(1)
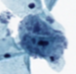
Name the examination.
Papanicolaou-stained cervical cytology.
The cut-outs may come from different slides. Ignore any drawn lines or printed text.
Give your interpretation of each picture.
Interpretation: Gardnerella vaginalis.
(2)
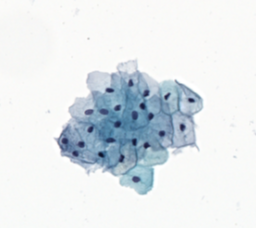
The finding here is intermediate squamous cell(s).
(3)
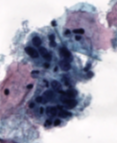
The finding here is adenocarcinoma in situ.
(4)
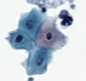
Read as squamous metaplasia.
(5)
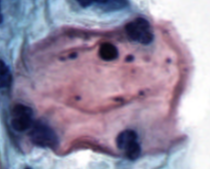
Seen here: superficial squamous cell(s) (category: normal cellular component).
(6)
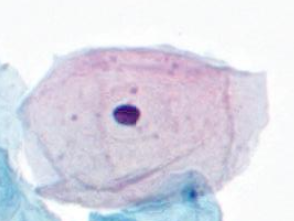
Seen here: superficial squamous cell(s) (category: normal cellular component).
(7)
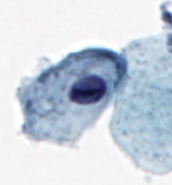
This shows intermediate squamous cell(s).
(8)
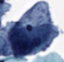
Read as Gardnerella vaginalis.